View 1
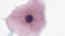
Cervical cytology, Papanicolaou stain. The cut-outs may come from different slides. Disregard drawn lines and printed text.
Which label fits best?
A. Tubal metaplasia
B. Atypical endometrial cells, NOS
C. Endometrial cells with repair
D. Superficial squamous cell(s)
D. Superficial squamous cell(s)
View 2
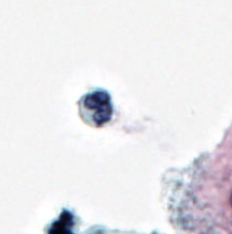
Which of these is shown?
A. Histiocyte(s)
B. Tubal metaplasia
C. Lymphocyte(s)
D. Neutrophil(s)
D. Neutrophil(s)
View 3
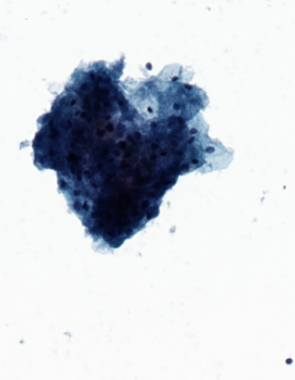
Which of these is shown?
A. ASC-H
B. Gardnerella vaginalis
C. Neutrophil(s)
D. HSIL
B. Gardnerella vaginalis